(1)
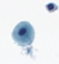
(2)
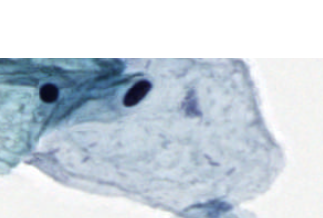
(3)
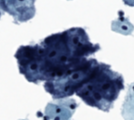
Gynecologic cytology (Pap test).
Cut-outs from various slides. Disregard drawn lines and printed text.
Image 1: squamous metaplasia
Image 2: intermediate squamous cell(s)
Image 3: Gardnerella vaginalis (shift in flora suggestive of bacterial vaginosis)